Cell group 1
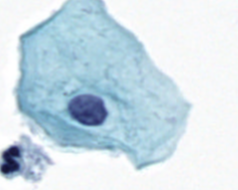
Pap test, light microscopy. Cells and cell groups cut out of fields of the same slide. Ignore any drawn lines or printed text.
{"finding": "intermediate squamous cell(s)", "category": "normal cellular component"}
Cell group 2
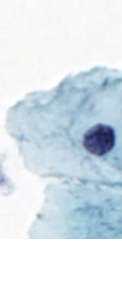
{"finding": "intermediate squamous cell(s)", "category": "normal cellular component"}
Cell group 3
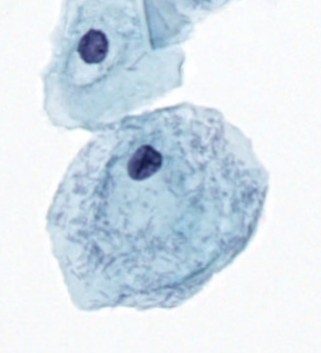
{"finding": "intermediate squamous cell(s)", "category": "normal cellular component"}
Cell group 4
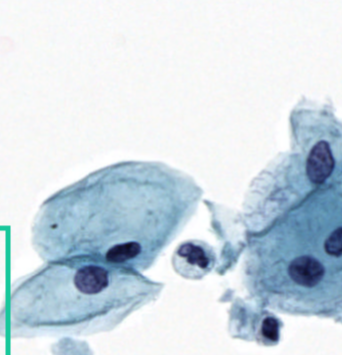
{"finding": "intermediate squamous cell(s)", "category": "normal cellular component"}
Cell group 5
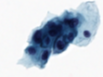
{"finding": "squamous metaplasia", "category": "non-neoplastic finding"}
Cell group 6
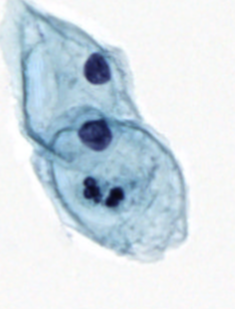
{"finding": "intermediate squamous cell(s)", "category": "normal cellular component"}
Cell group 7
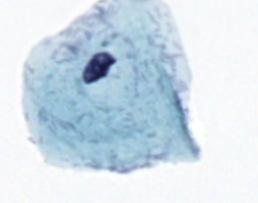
{"finding": "intermediate squamous cell(s)", "category": "normal cellular component"}
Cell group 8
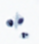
{"finding": "neutrophil(s)"}